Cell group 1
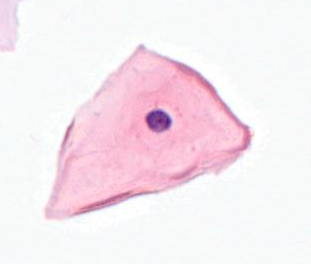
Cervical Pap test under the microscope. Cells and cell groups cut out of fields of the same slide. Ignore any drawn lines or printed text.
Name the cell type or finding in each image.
Superficial squamous cell(s). Category: normal cellular component.
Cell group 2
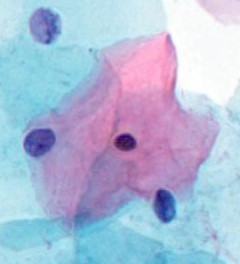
Read as superficial squamous cell(s).
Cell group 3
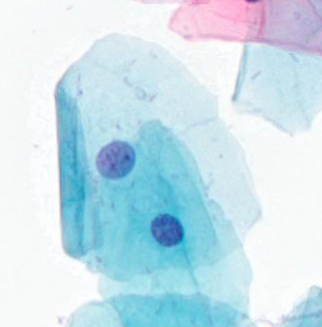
Read as intermediate squamous cell(s).
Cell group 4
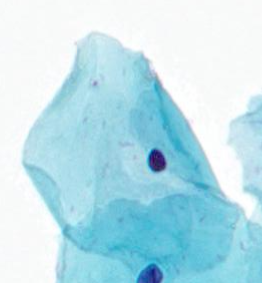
Interpretation: superficial squamous cell(s).